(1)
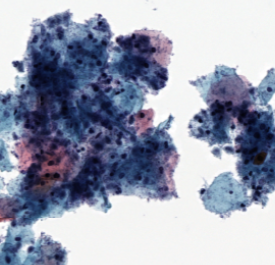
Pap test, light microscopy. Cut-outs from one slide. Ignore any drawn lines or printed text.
Interpretation: shift in flora suggestive of bacterial vaginosis.
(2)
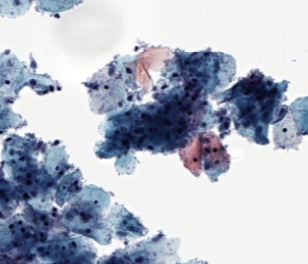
Shift in flora suggestive of bacterial vaginosis. Category: organism.
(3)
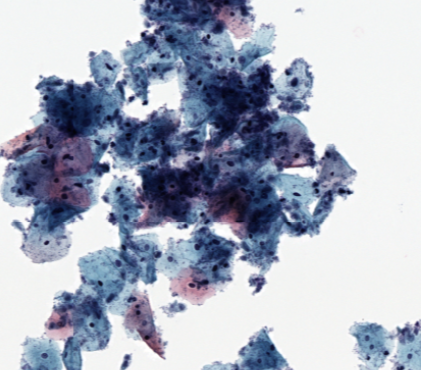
Interpretation: shift in flora suggestive of bacterial vaginosis.
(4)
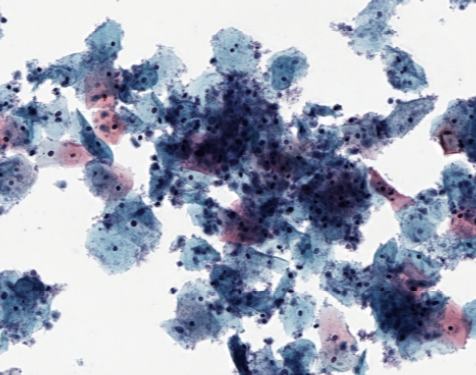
Shift in flora suggestive of bacterial vaginosis. Category: organism.